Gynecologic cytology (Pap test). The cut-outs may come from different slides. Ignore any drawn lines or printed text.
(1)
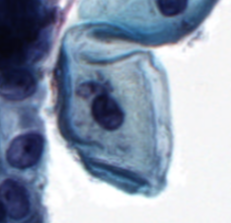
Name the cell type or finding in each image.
Intermediate squamous cell(s).
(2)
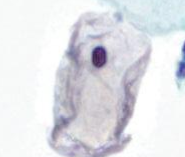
Interpretation: superficial squamous cell(s).
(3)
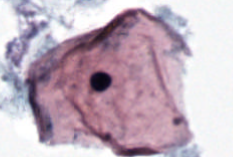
Seen here: superficial squamous cell(s) (category: normal cellular component).
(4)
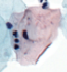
Read as superficial squamous cell(s).
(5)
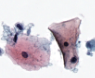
Seen here: superficial squamous cell(s) (category: normal cellular component).
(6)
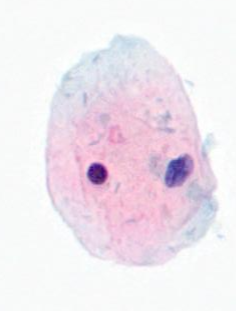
The finding here is superficial squamous cell(s).